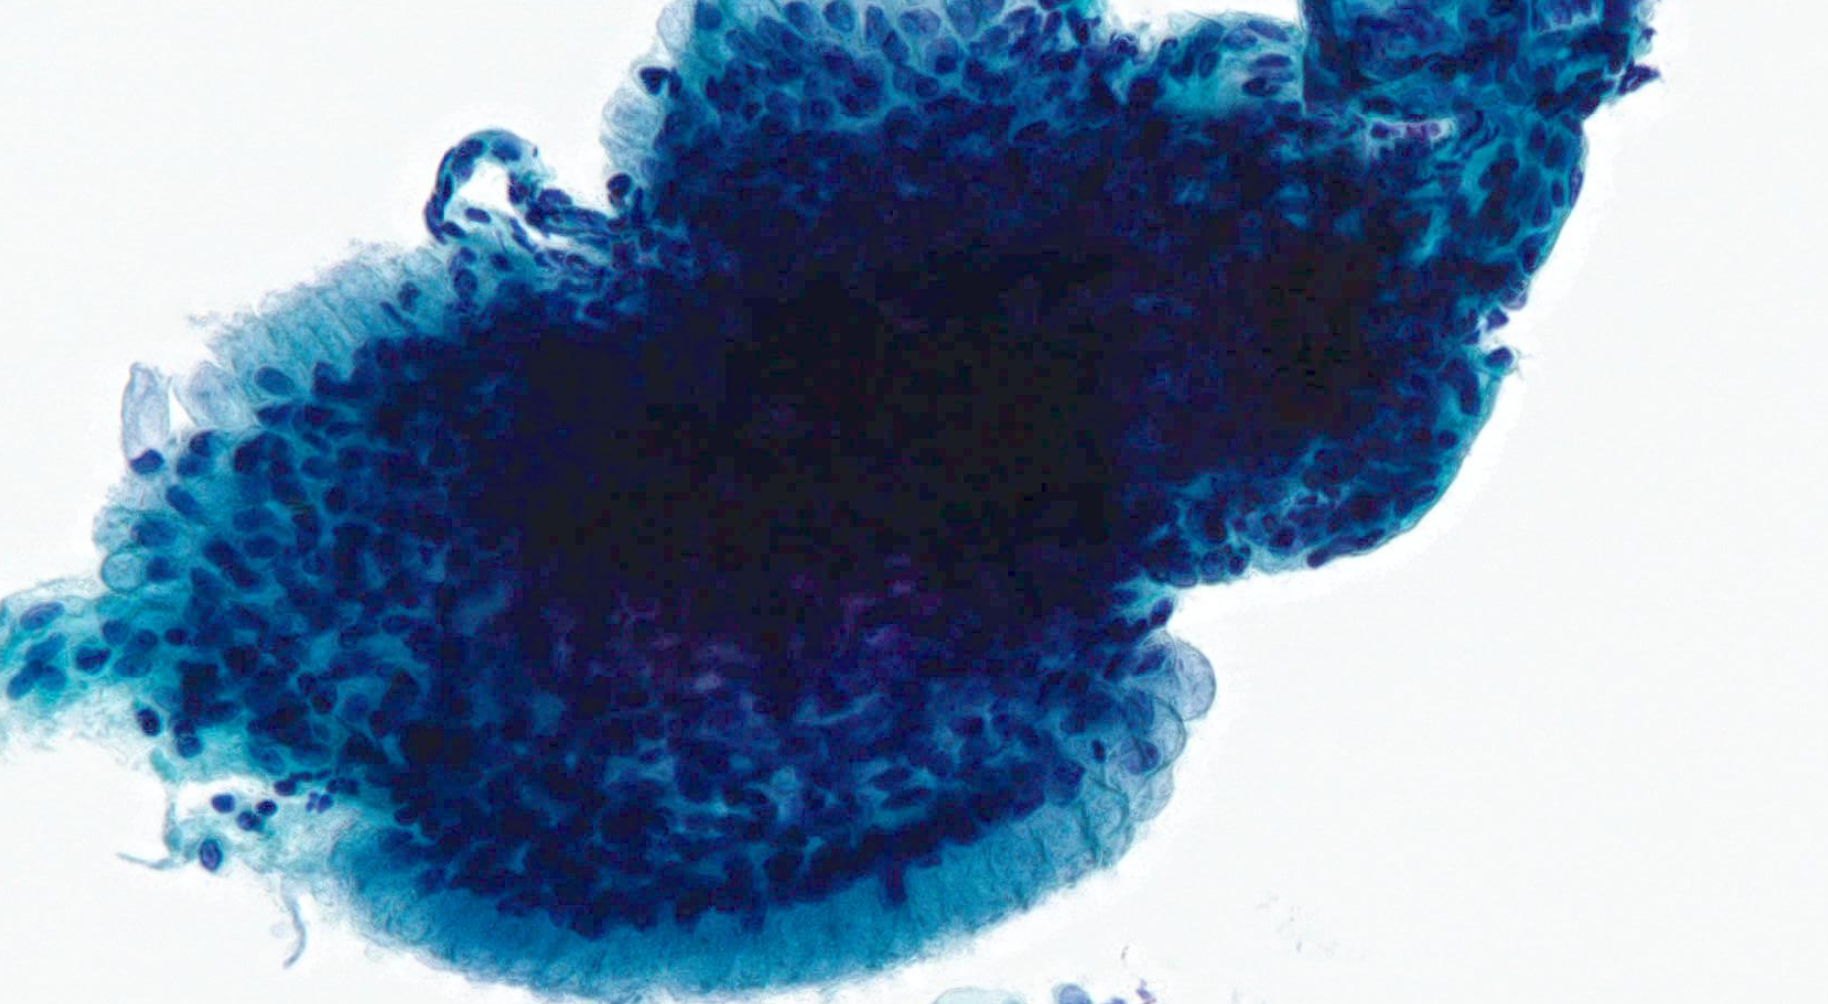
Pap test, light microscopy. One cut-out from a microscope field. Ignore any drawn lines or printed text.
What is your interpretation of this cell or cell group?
Interpretation: endocervical glandular cell(s).